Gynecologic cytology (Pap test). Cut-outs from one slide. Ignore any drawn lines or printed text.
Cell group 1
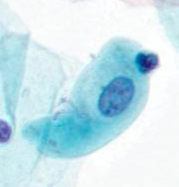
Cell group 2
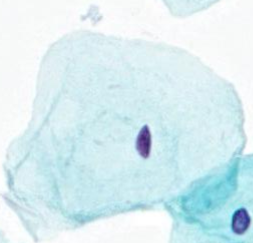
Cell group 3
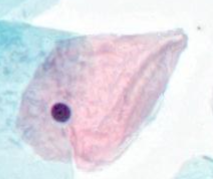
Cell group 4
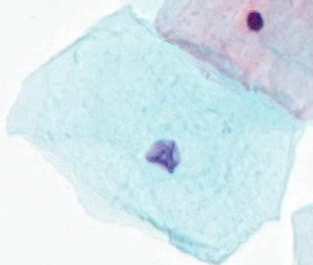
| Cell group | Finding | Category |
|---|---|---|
| 1 | squamous metaplasia | non-neoplastic finding |
| 2 | superficial squamous cell(s) | normal cellular component |
| 3 | superficial squamous cell(s) | normal cellular component |
| 4 | intermediate squamous cell(s) | normal cellular component |